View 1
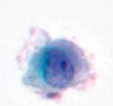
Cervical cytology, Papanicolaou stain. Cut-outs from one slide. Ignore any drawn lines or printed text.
Finding: HSIL
Category: epithelial cell abnormality, squamous
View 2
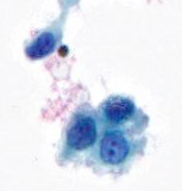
Finding: HSIL
Category: epithelial cell abnormality, squamous
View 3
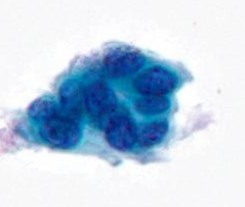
Finding: HSIL
Category: epithelial cell abnormality, squamous
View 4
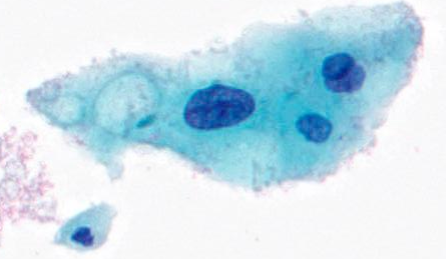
Finding: LSIL
Category: epithelial cell abnormality, squamous
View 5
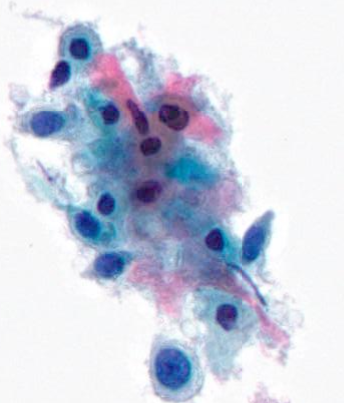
Finding: squamous cell carcinoma (SCC)
Category: epithelial cell abnormality, squamous